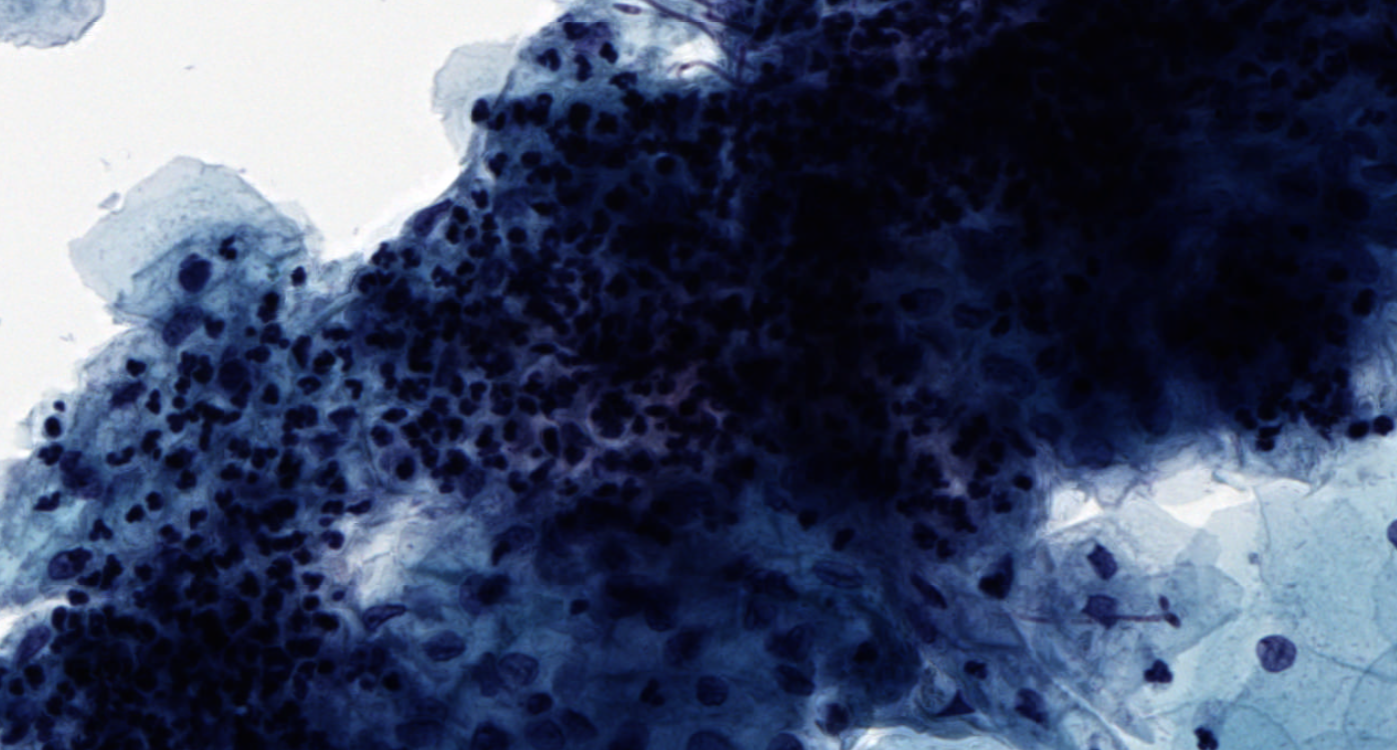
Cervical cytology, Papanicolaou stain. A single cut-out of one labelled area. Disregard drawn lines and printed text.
Finding: Candida spp.
Category: organism